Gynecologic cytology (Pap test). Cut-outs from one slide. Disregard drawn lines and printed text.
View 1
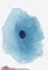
The finding here is superficial squamous cell(s).
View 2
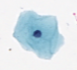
Seen here: intermediate squamous cell(s) (category: normal cellular component).
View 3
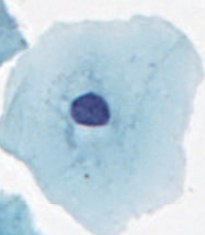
The finding here is intermediate squamous cell(s).
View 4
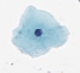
Read as intermediate squamous cell(s).
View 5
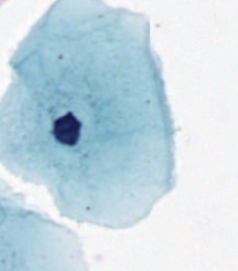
Read as intermediate squamous cell(s).